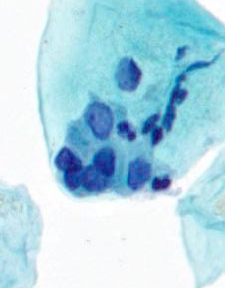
Papanicolaou-stained cervical cytology.
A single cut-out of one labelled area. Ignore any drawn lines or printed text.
The finding here is HSIL.